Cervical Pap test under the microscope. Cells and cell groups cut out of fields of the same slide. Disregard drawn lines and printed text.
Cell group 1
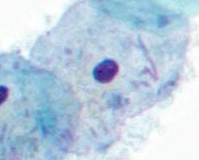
Seen here: Gardnerella vaginalis (category: organism).
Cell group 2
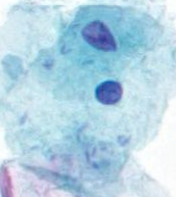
Read as intermediate squamous cell(s).
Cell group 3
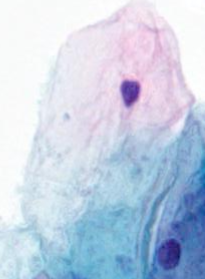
This shows superficial squamous cell(s).
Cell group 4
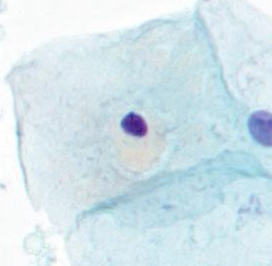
This shows superficial squamous cell(s).
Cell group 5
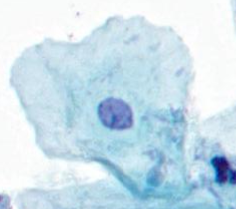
The finding here is intermediate squamous cell(s).
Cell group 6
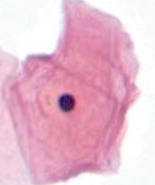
The finding here is superficial squamous cell(s).